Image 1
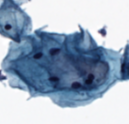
Cervical Pap test under the microscope.
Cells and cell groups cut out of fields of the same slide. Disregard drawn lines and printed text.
Interpretation: intermediate squamous cell(s).
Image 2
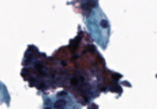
Interpretation: shift in flora suggestive of bacterial vaginosis.
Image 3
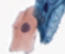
Interpretation: keratotic change.
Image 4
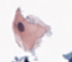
This shows keratotic change.
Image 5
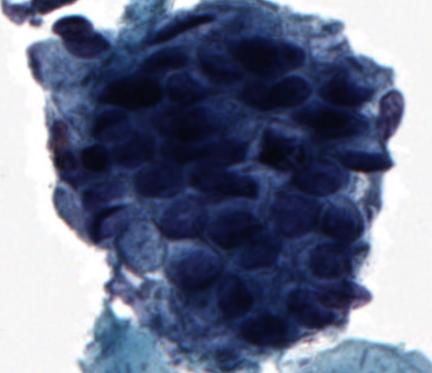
Endocervical cell(s).